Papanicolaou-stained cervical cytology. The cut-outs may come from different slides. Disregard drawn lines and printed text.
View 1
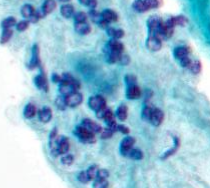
This shows polymorphonuclear neutrophil(s).
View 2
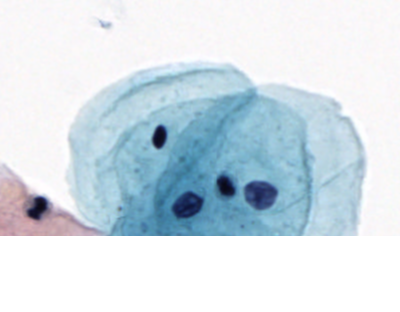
This shows intermediate squamous cell(s).
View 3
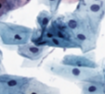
Interpretation: Candida spp.
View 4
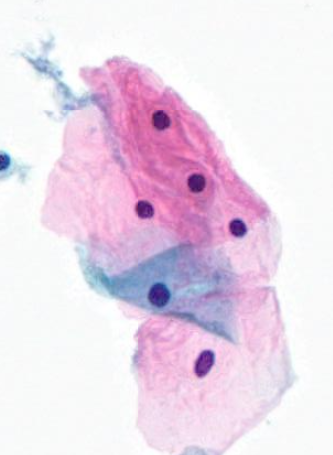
Seen here: superficial squamous cell(s) (category: normal cellular component).
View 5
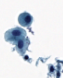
Seen here: parabasal cell(s) (category: normal cellular component).
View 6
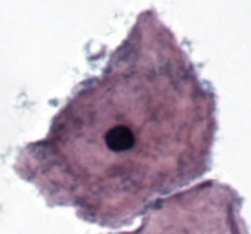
The finding here is superficial squamous cell(s).
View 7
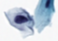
Seen here: low-grade squamous intraepithelial lesion (LSIL) (category: epithelial cell abnormality, squamous).
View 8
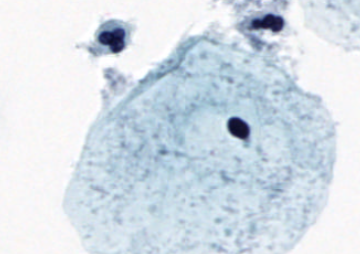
Superficial squamous cell(s).